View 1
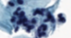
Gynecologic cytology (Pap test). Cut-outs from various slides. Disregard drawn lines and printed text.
Read as neutrophil(s).
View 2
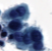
Atypical squamous cells, cannot exclude HSIL (ASC-H).
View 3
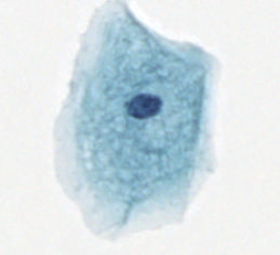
This shows intermediate squamous cell(s).
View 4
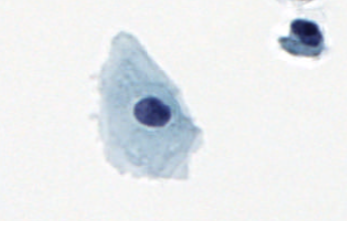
Interpretation: intermediate squamous cell(s).
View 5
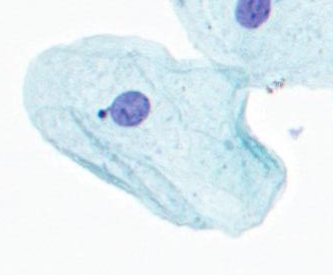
Intermediate squamous cell(s).
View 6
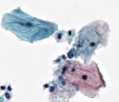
Interpretation: superficial squamous cell(s).